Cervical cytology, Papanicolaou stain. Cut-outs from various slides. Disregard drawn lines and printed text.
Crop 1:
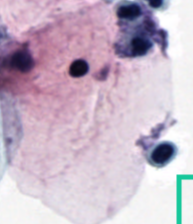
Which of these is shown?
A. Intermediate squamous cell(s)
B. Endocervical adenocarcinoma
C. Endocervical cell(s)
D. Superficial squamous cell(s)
D. Superficial squamous cell(s)
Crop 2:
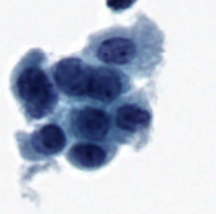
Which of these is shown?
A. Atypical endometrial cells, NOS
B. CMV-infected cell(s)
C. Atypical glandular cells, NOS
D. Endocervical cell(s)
D. Endocervical cell(s)
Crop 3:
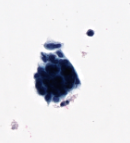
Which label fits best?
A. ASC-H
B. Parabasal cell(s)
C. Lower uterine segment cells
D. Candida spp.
A. ASC-H